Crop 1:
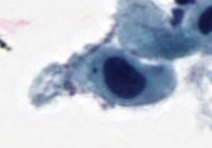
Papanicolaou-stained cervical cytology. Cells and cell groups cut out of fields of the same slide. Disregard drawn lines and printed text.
Atypical squamous cells, cannot exclude HSIL (ASC-H).
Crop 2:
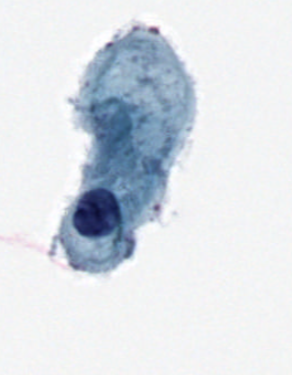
Seen here: intermediate squamous cell(s) (category: normal cellular component).
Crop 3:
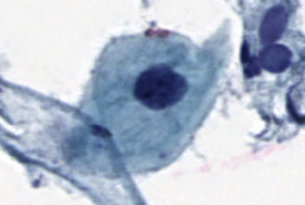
Read as intermediate squamous cell(s).
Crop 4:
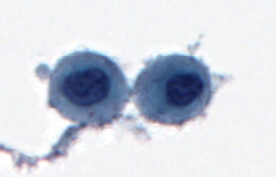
Atypical squamous cells, cannot exclude HSIL (ASC-H).